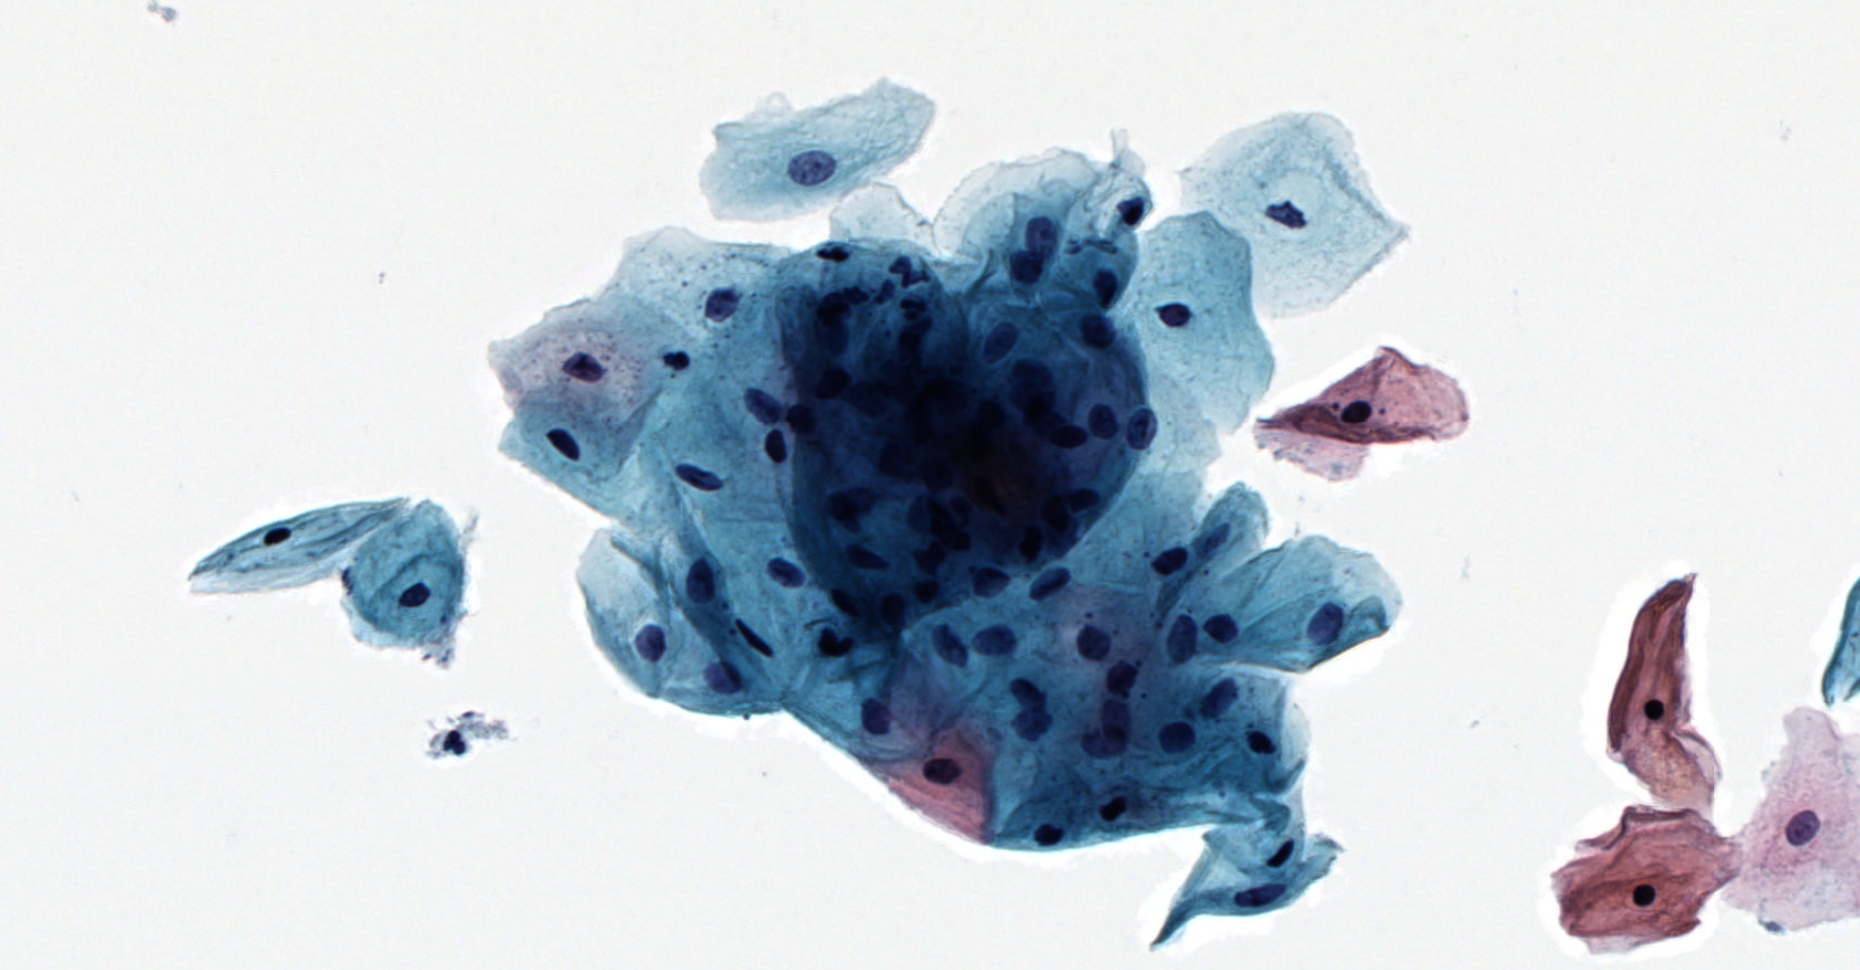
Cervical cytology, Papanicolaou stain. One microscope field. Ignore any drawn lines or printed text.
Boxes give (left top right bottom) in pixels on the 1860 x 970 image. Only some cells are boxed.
1. Superficial squamous cell(s): (167 414 493 724)
2. Intermediate squamous cell(s): (509 56 1529 891)
3. Superficial squamous cell(s): (1557 577 1824 823)